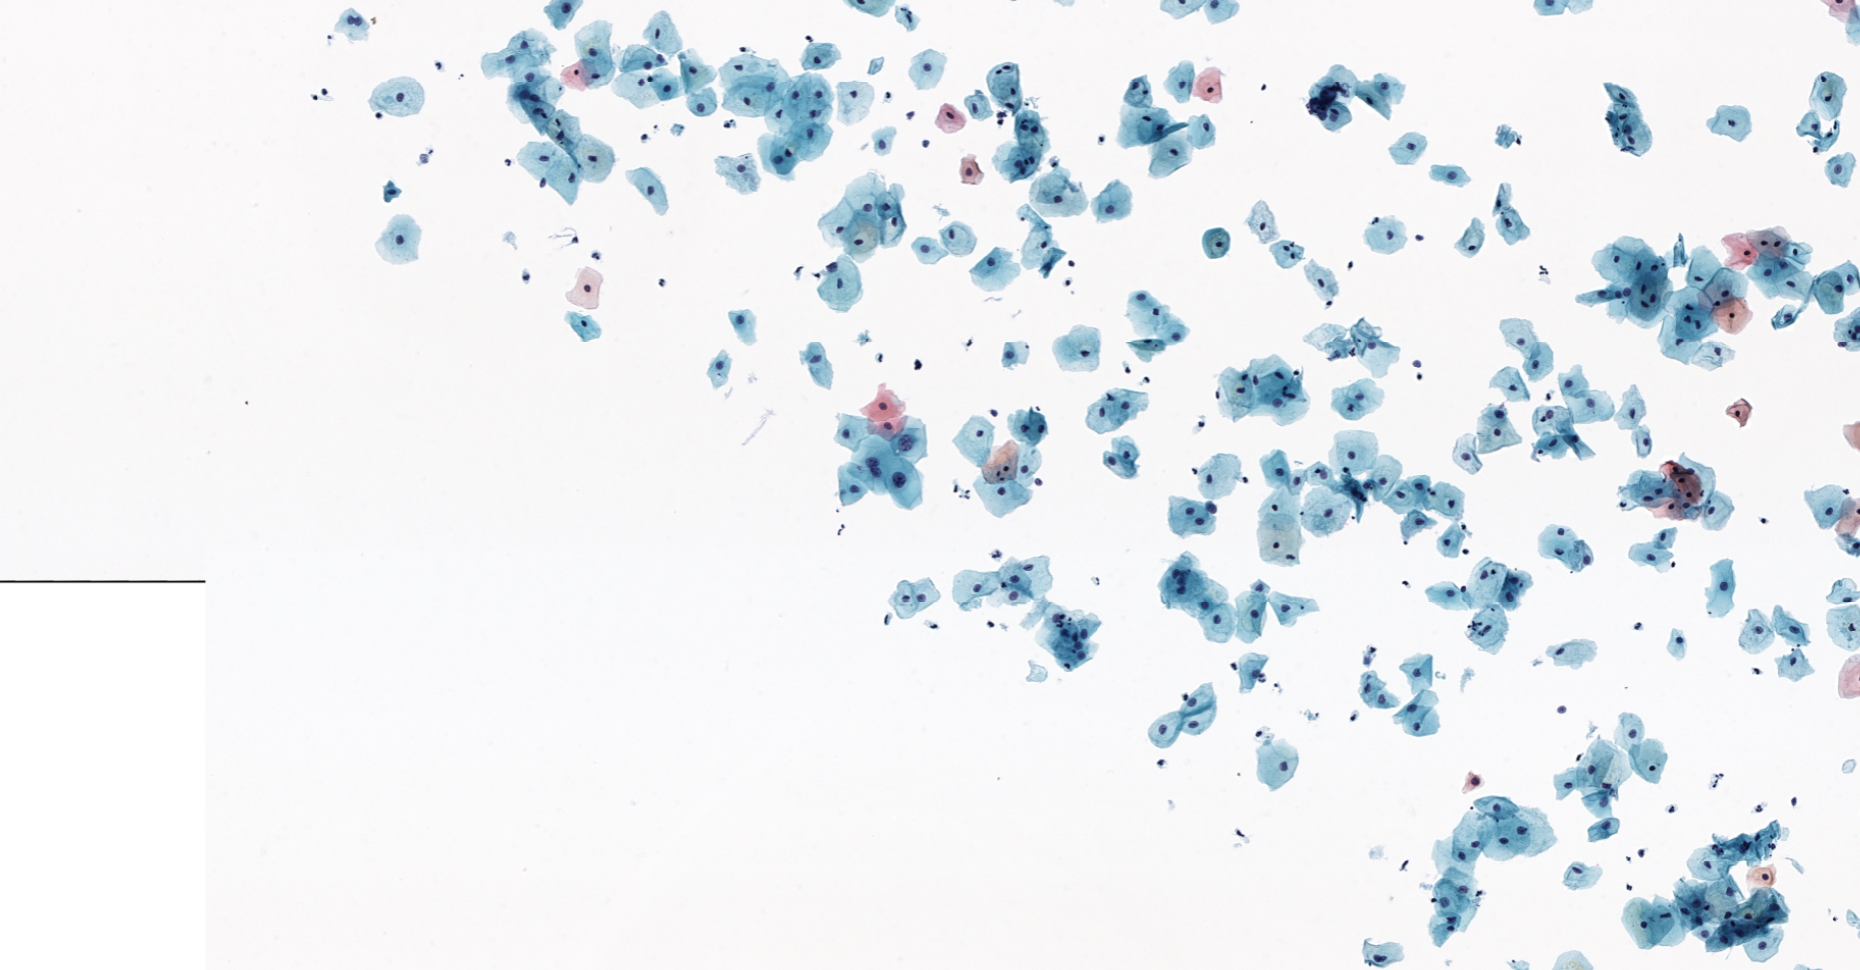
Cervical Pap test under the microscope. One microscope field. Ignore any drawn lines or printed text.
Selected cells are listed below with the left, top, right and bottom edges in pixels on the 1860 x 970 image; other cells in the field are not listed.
1. LSIL: left=795, top=388, right=1025, bottom=539